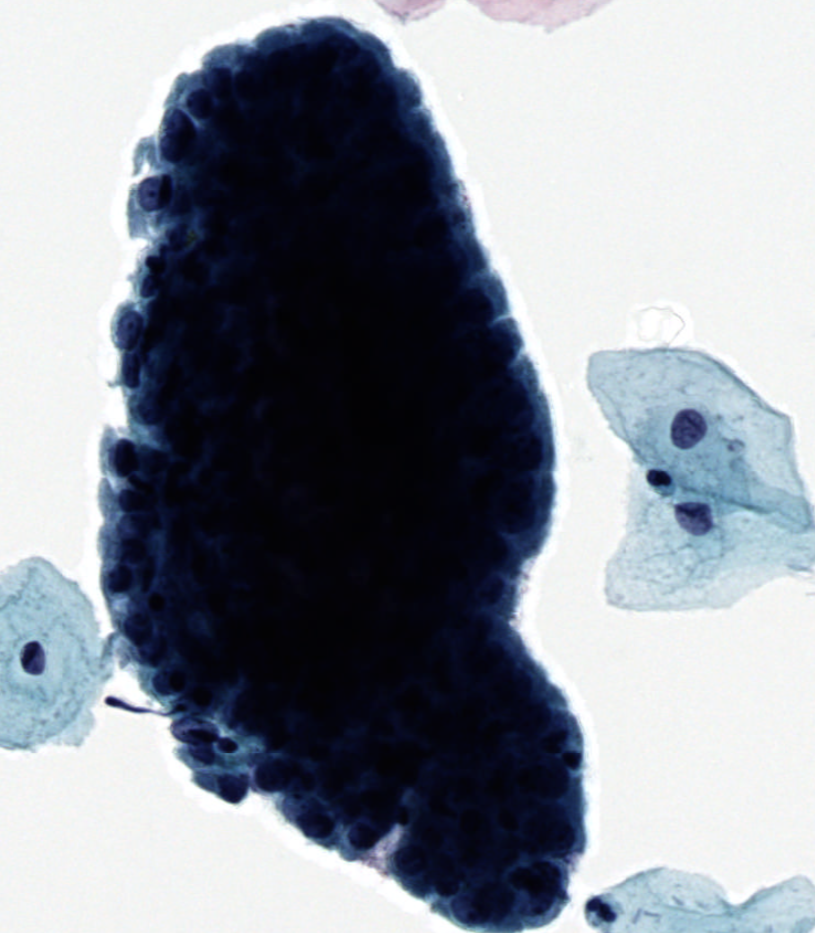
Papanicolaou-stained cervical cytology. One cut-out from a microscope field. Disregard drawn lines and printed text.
The finding here is endometrial cells.